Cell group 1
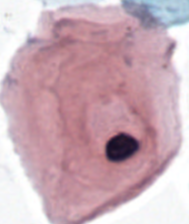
Cervical Pap test under the microscope.
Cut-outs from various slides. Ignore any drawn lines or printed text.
The finding here is superficial squamous cell(s).
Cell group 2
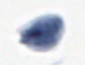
Trichomonas vaginalis. Category: organism.
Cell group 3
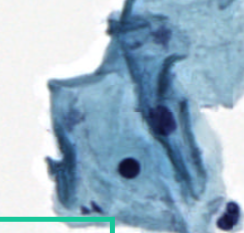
Seen here: intermediate squamous cell(s) (category: normal cellular component).
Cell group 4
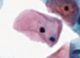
Seen here: superficial squamous cell(s) (category: normal cellular component).
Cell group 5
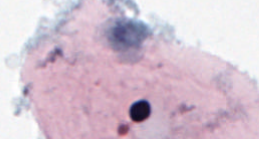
Superficial squamous cell(s).
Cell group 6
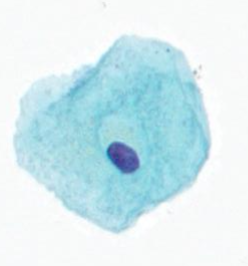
The finding here is intermediate squamous cell(s).